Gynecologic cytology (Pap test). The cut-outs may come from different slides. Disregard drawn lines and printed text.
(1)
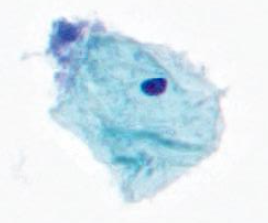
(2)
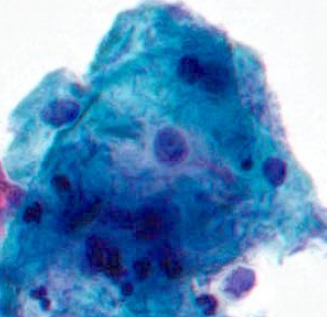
{"image_1": "superficial squamous cell(s)", "image_2": "Gardnerella vaginalis"}